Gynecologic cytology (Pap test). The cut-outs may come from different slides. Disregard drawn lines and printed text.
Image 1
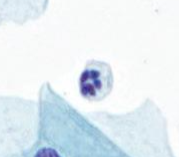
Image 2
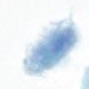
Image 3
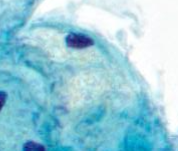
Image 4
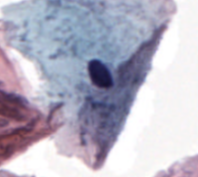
Image 1: neutrophil(s)
Image 2: Trichomonas vaginalis
Image 3: superficial squamous cell(s)
Image 4: superficial squamous cell(s)